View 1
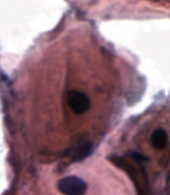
Pap test, light microscopy.
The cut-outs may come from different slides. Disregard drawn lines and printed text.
{"finding": "superficial squamous cell(s)", "category": "normal cellular component"}
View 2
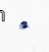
{"finding": "neutrophil(s)"}
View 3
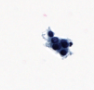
{"finding": "ASC-H", "category": "epithelial cell abnormality, squamous"}
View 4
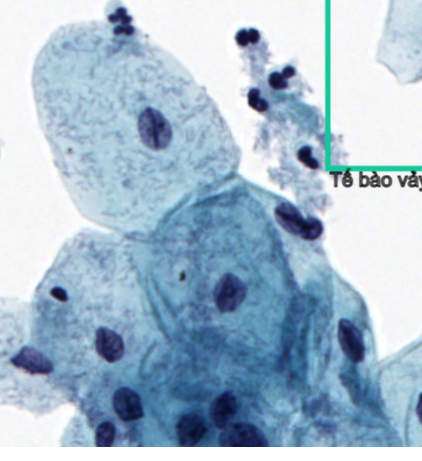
{"finding": "intermediate squamous cell(s)", "category": "normal cellular component"}
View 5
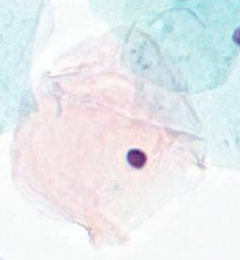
{"finding": "superficial squamous cell(s)", "category": "normal cellular component"}